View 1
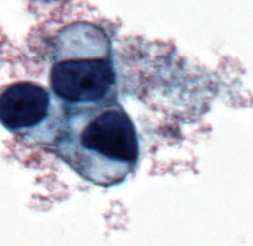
Pap test, light microscopy.
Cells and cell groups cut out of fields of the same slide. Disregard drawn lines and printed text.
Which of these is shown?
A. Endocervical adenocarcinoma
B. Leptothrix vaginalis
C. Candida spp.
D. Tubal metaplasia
A. Endocervical adenocarcinoma
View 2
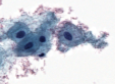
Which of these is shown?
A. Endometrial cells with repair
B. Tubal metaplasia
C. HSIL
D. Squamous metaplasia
D. Squamous metaplasia